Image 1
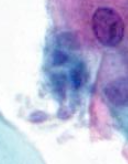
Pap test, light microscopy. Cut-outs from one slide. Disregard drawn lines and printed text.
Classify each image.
Read as Trichomonas vaginalis.
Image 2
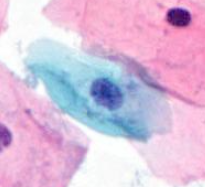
The finding here is squamous metaplasia.